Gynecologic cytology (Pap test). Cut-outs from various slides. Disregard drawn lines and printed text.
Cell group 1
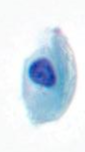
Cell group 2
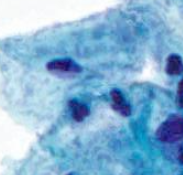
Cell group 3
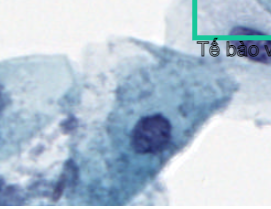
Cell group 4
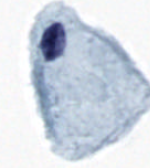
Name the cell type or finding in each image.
Cell group 1: squamous metaplasia
Cell group 2: Gardnerella vaginalis (shift in flora suggestive of bacterial vaginosis)
Cell group 3: intermediate squamous cell(s)
Cell group 4: intermediate squamous cell(s)